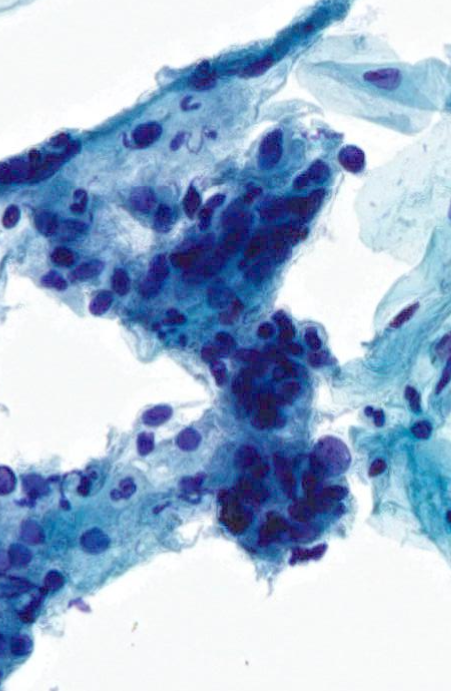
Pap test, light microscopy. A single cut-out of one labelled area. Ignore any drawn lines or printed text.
Seen here: atypical endocervical cells, favor neoplastic (category: epithelial cell abnormality, glandular).